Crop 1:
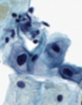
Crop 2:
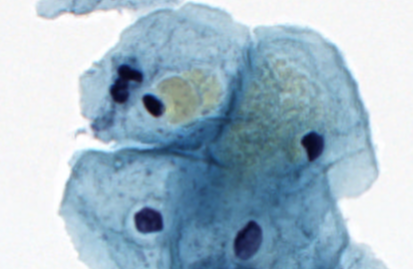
Papanicolaou-stained cervical cytology.
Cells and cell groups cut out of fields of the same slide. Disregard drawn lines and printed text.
Crop 1: low-grade squamous intraepithelial lesion (LSIL)
Crop 2: intermediate squamous cell(s)